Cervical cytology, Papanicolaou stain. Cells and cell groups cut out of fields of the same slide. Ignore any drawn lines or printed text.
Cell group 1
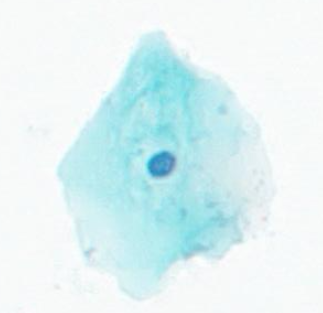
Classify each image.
Superficial squamous cell(s). Category: normal cellular component.
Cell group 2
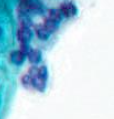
Polymorphonuclear neutrophil(s).
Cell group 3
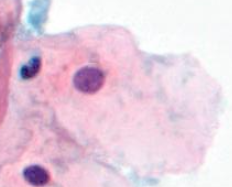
Intermediate squamous cell(s).
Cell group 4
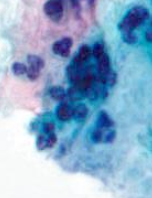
Read as polymorphonuclear neutrophil(s).
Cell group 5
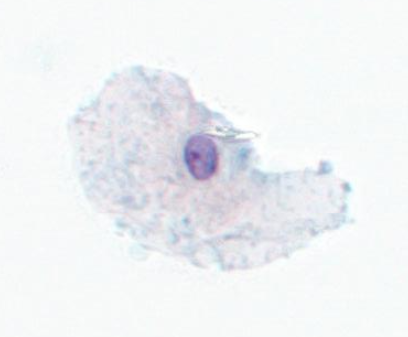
Read as Gardnerella vaginalis (shift in flora suggestive of bacterial vaginosis).
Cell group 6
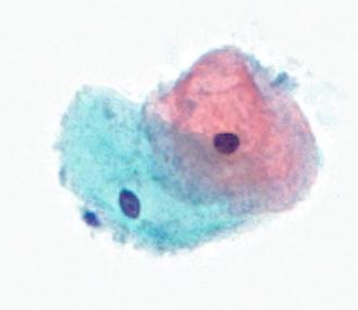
Interpretation: superficial squamous cell(s).
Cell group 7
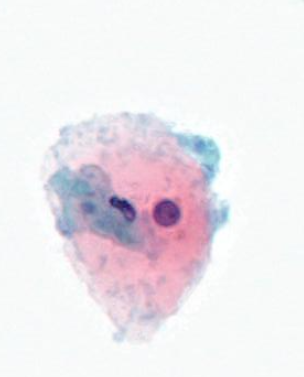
This shows Gardnerella vaginalis (shift in flora suggestive of bacterial vaginosis).
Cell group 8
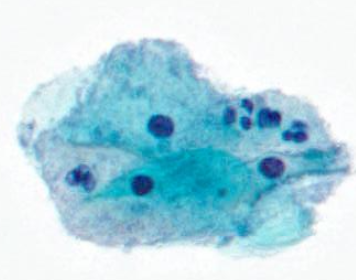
Gardnerella vaginalis (shift in flora suggestive of bacterial vaginosis).